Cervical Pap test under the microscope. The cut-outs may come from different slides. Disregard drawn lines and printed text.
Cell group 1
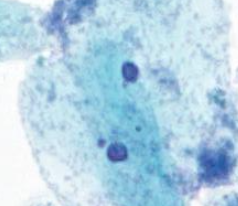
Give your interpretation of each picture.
Seen here: superficial squamous cell(s) (category: normal cellular component).
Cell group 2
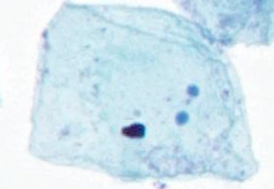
Interpretation: superficial squamous cell(s).
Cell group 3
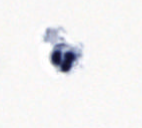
This shows neutrophil(s).